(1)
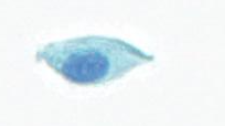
Gynecologic cytology (Pap test).
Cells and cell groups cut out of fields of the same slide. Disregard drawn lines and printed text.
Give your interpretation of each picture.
Squamous metaplasia.
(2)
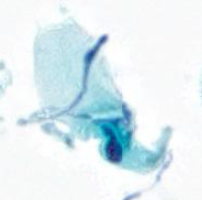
Read as squamous metaplasia.
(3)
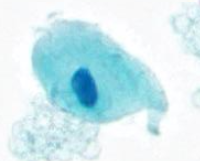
Interpretation: squamous metaplasia.
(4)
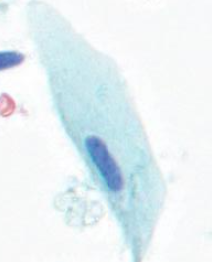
Seen here: squamous metaplasia (category: non-neoplastic finding).
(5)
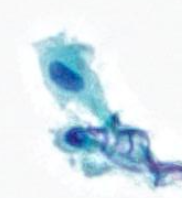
Squamous metaplasia. Category: non-neoplastic finding.